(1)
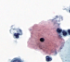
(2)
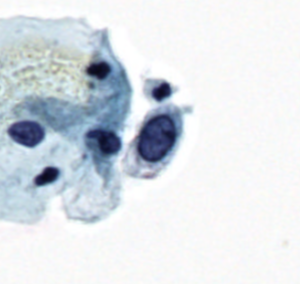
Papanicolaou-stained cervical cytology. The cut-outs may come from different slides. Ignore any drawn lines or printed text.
Image 1: superficial squamous cell(s)
Image 2: HSIL